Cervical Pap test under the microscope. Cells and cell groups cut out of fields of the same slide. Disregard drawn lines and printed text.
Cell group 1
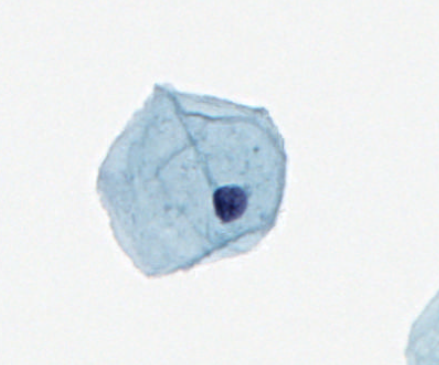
Intermediate squamous cell(s). Category: normal cellular component.
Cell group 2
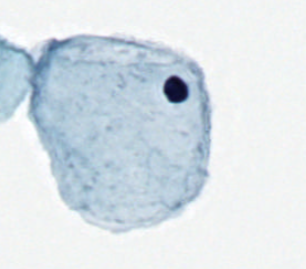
The finding here is superficial squamous cell(s).
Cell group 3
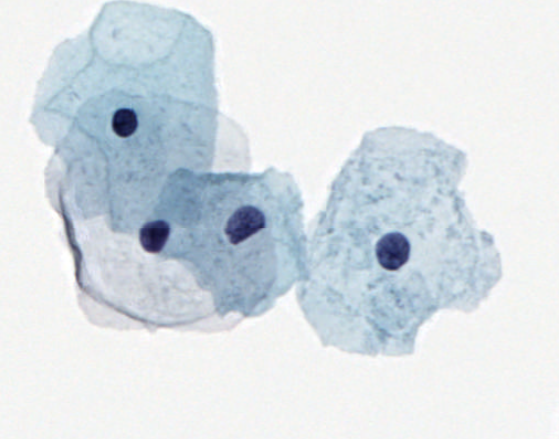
Interpretation: intermediate squamous cell(s).